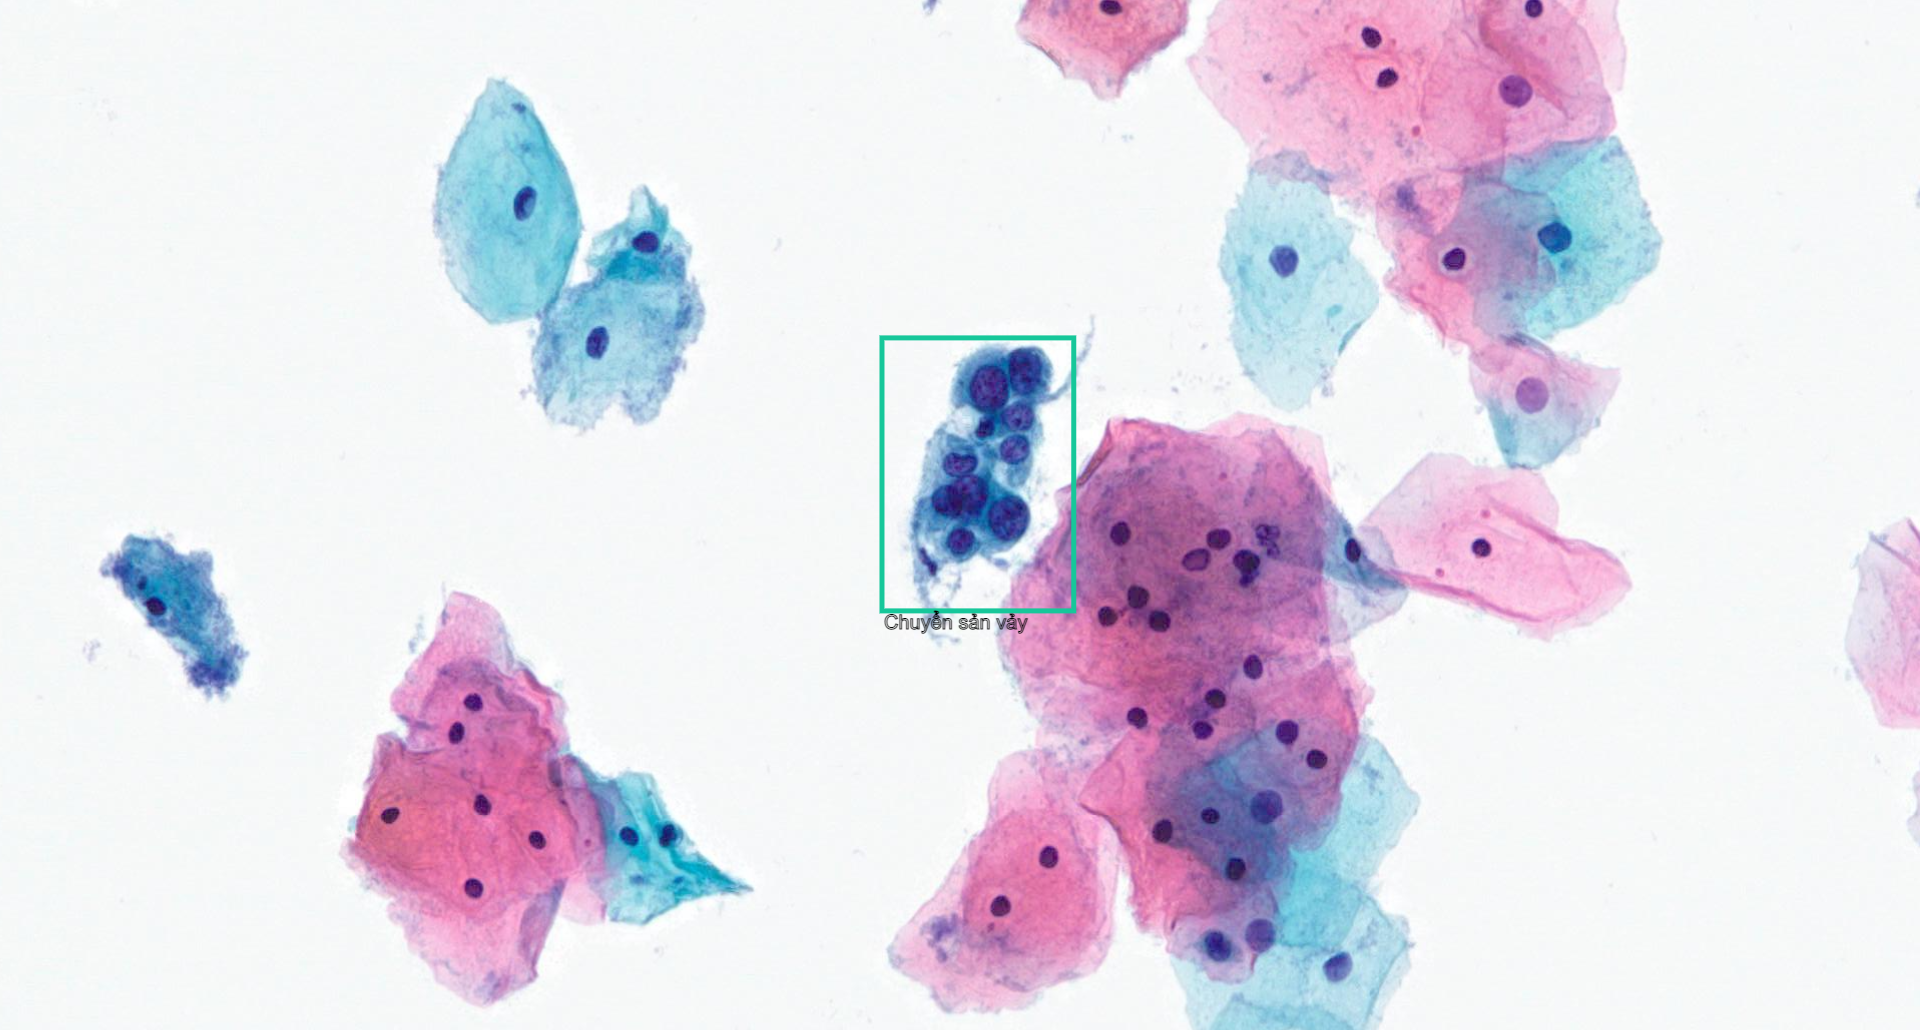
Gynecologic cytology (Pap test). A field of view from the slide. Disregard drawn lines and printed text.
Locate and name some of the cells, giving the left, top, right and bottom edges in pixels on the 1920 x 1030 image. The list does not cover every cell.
Superficial squamous cell(s) at left=284, top=582, right=758, bottom=1026
Intermediate squamous cell(s) at left=390, top=58, right=760, bottom=480
ASC-H at left=882, top=338, right=1074, bottom=611
Intermediate squamous cell(s) at left=1196, top=130, right=1396, bottom=437
Superficial squamous cell(s) at left=1338, top=446, right=1651, bottom=663